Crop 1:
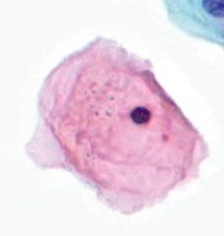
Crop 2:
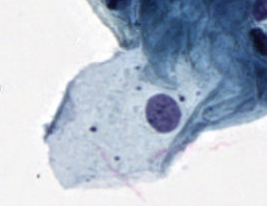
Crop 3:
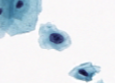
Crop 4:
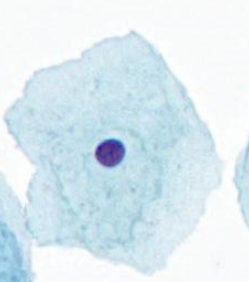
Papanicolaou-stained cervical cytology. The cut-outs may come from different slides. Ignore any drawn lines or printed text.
Crop 1: superficial squamous cell(s)
Crop 2: intermediate squamous cell(s)
Crop 3: ASC-US
Crop 4: superficial squamous cell(s)